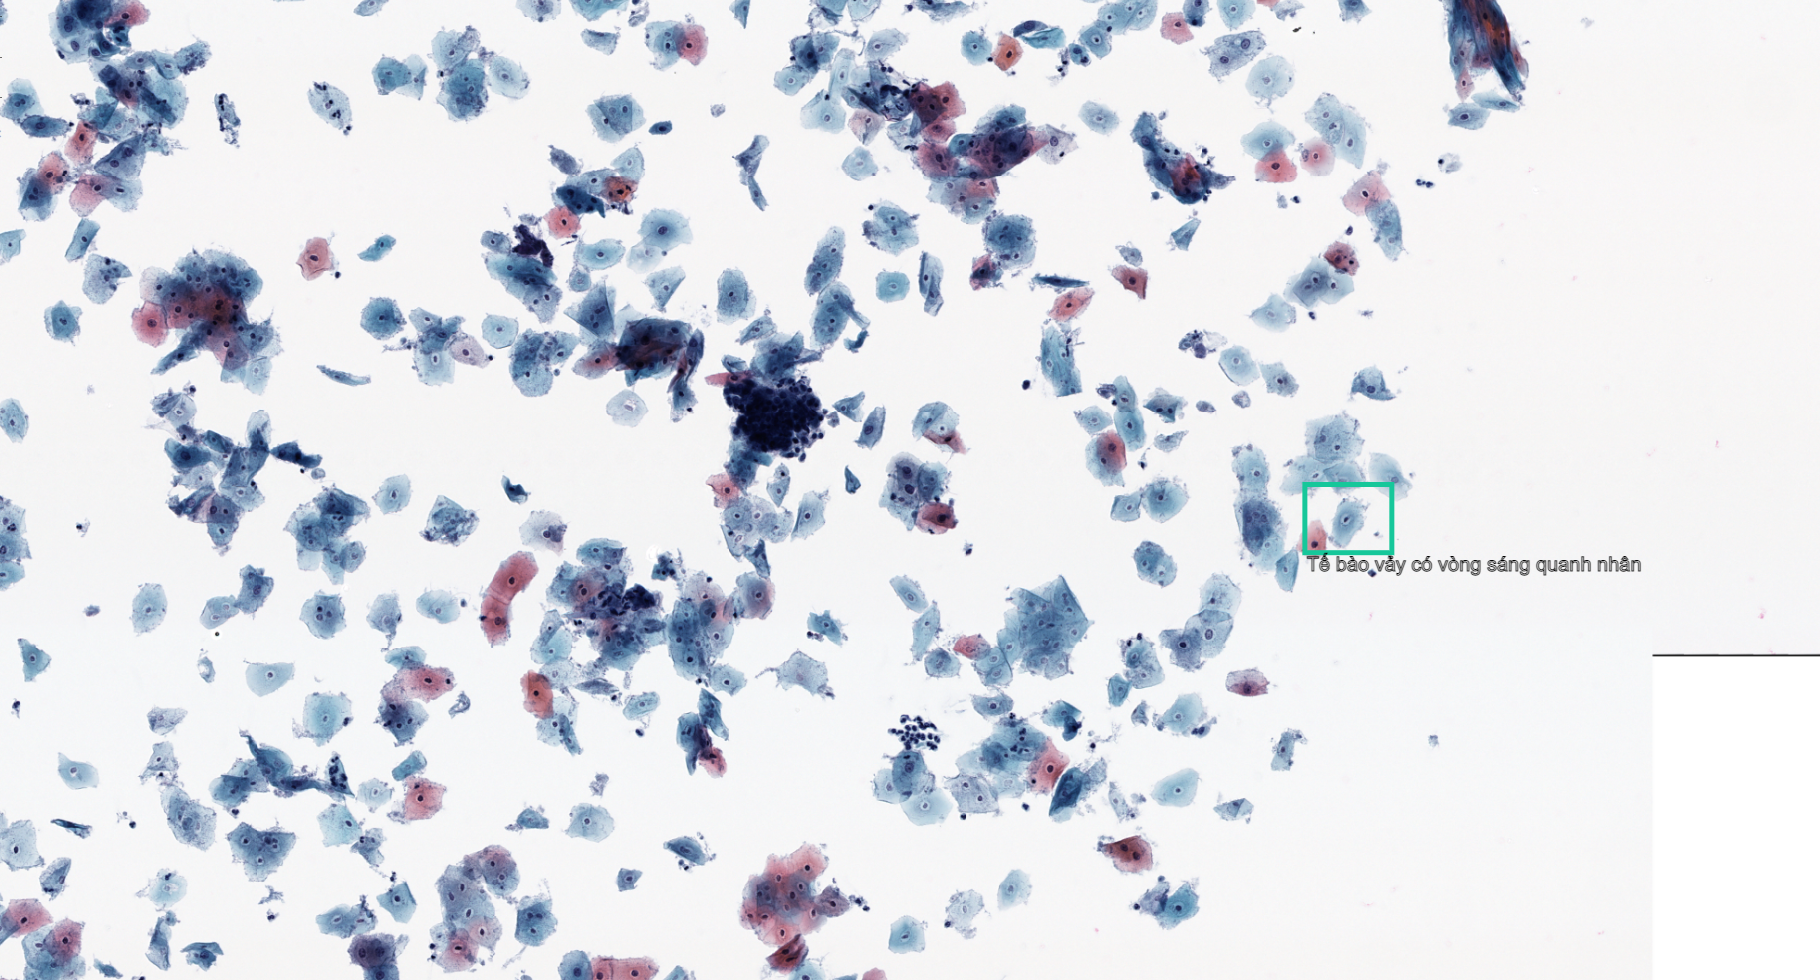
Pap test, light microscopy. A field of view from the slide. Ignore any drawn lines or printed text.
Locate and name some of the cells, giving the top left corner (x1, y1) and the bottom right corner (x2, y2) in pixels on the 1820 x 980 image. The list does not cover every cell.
1. Squamous cell(s) with a perinuclear halo: x1=192, y1=792, x2=325, y2=909
2. Squamous cell(s) with a perinuclear halo: x1=222, y1=635, x2=316, y2=716
3. Squamous cell(s) with a perinuclear halo: x1=862, y1=554, x2=956, y2=639
4. Squamous cell(s) with a perinuclear halo: x1=1305, y1=484, x2=1392, y2=553